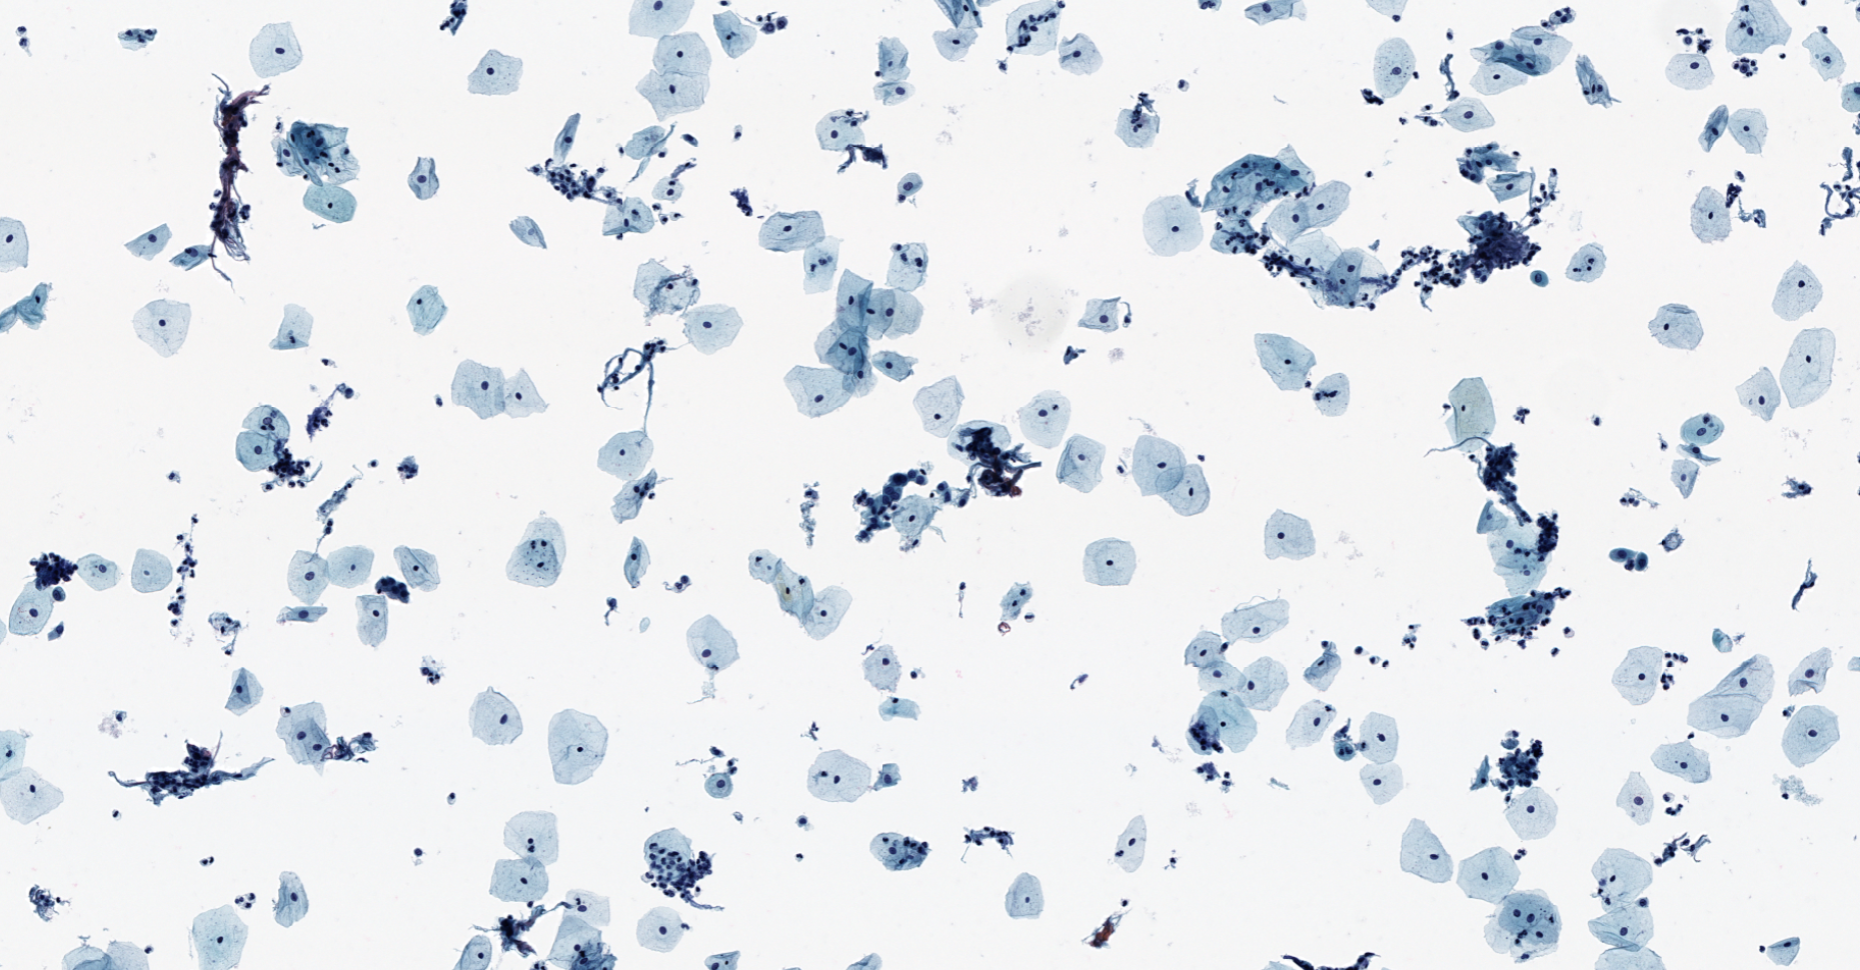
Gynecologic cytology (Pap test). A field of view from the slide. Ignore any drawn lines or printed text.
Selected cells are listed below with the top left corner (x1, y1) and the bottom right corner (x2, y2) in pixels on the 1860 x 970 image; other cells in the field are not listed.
1. Polymorphonuclear neutrophil(s): x1=154, y1=515, x2=223, y2=640
2. Polymorphonuclear neutrophil(s): x1=1168, y1=65, x2=1207, y2=103
3. Squamous metaplasia: x1=1599, y1=532, x2=1676, y2=589